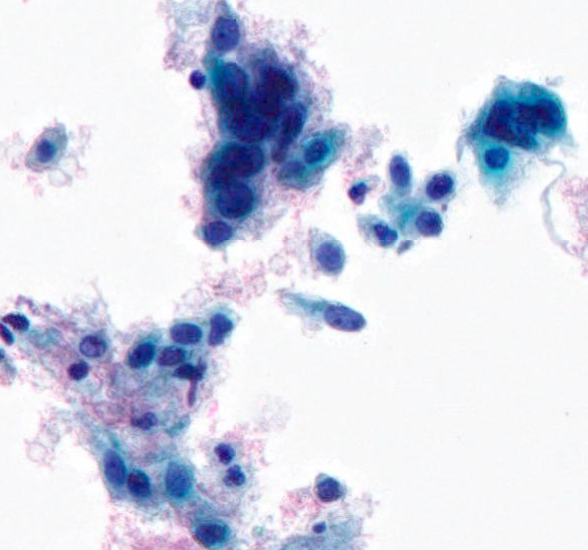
Pap test, light microscopy.
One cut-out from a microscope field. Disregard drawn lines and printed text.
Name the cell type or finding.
High-grade squamous intraepithelial lesion (HSIL).